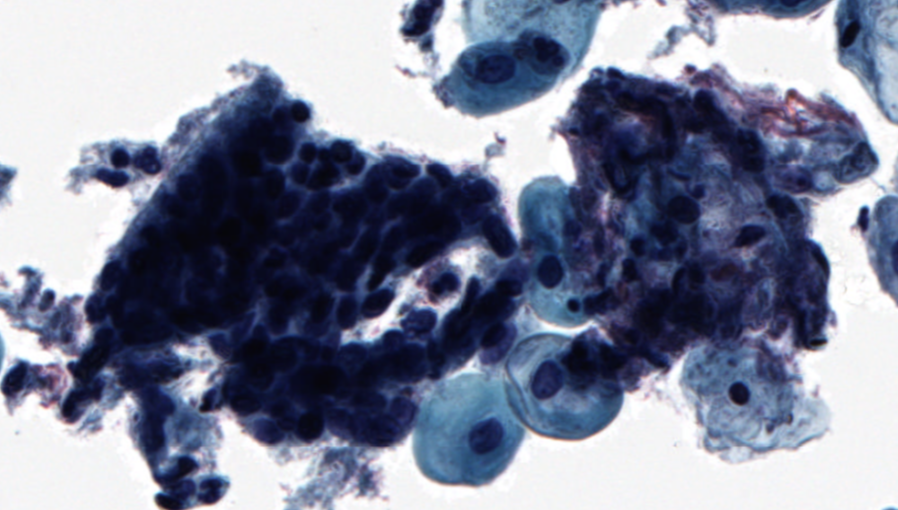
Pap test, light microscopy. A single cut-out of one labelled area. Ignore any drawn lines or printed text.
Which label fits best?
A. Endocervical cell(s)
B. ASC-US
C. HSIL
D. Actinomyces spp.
A. Endocervical cell(s)